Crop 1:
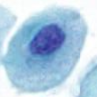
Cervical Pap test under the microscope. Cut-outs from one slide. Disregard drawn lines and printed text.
{"finding": "LSIL", "category": "epithelial cell abnormality, squamous"}
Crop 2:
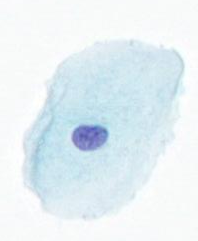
{"finding": "intermediate squamous cell(s)", "category": "normal cellular component"}
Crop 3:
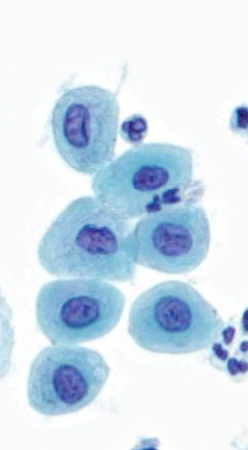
{"finding": "ASC-US", "category": "epithelial cell abnormality, squamous"}
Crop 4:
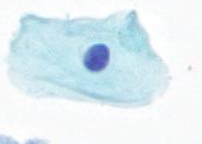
{"finding": "intermediate squamous cell(s)", "category": "normal cellular component"}
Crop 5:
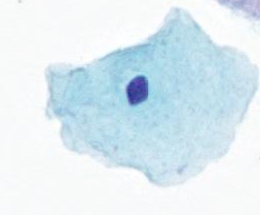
{"finding": "intermediate squamous cell(s)", "category": "normal cellular component"}
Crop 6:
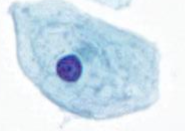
{"finding": "intermediate squamous cell(s)", "category": "normal cellular component"}
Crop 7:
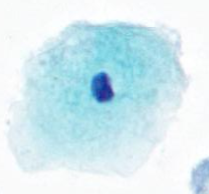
{"finding": "intermediate squamous cell(s)", "category": "normal cellular component"}
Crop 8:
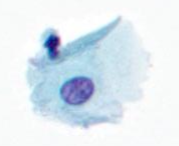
{"finding": "ASC-US", "category": "epithelial cell abnormality, squamous"}